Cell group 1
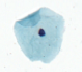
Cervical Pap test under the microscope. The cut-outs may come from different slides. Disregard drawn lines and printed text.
Superficial squamous cell(s).
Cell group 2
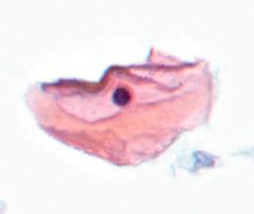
Read as superficial squamous cell(s).
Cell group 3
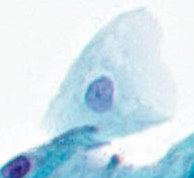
Read as intermediate squamous cell(s).
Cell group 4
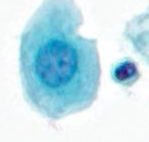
Interpretation: intermediate squamous cell(s).
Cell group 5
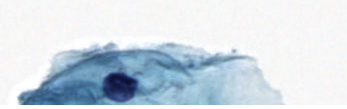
Seen here: intermediate squamous cell(s) (category: normal cellular component).
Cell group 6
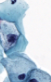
The finding here is low-grade squamous intraepithelial lesion (LSIL).
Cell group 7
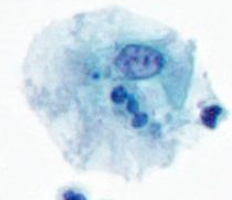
The finding here is atypical squamous cells of undetermined significance (ASC-US).
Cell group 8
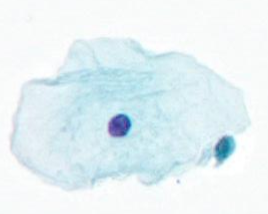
Read as intermediate squamous cell(s).